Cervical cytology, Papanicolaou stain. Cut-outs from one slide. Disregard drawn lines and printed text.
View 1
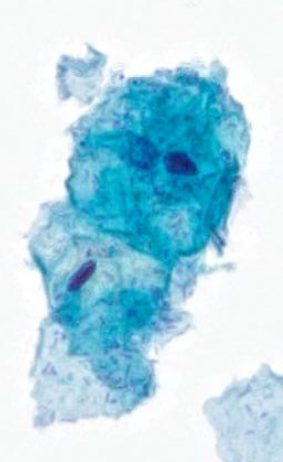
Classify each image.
Intermediate squamous cell(s). Category: normal cellular component.
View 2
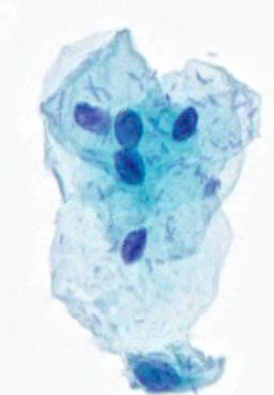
Intermediate squamous cell(s). Category: normal cellular component.
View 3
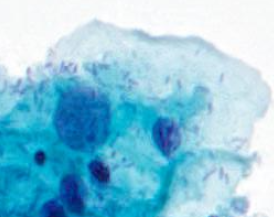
This shows LSIL.
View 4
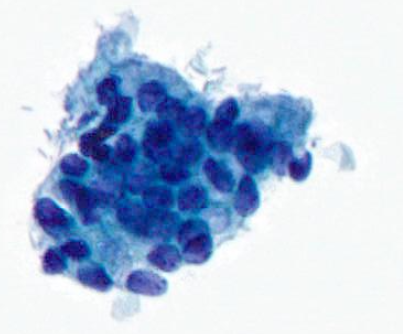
Seen here: endocervical glandular cell(s) (category: normal cellular component).
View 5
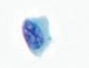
The finding here is parabasal cell(s).